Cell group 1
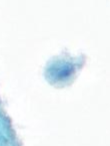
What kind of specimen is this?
Cervical Pap test under the microscope.
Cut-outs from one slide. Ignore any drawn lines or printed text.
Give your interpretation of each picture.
Read as Trichomonas vaginalis.
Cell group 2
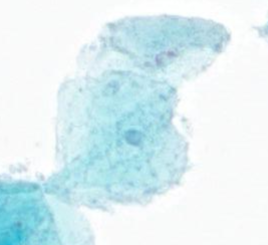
Seen here: superficial squamous cell(s) (category: normal cellular component).
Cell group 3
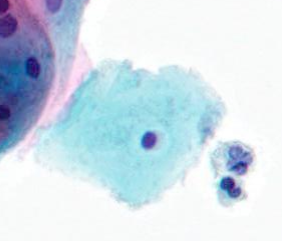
This shows Trichomonas vaginalis.
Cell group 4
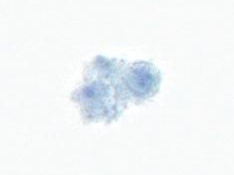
The finding here is Trichomonas vaginalis.